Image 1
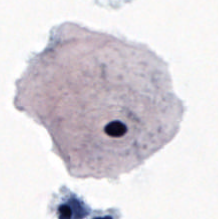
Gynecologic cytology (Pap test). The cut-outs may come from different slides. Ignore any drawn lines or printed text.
Finding: superficial squamous cell(s)
Category: normal cellular component
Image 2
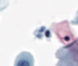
Finding: Trichomonas vaginalis
Category: organism
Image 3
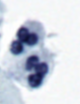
Finding: neutrophil(s)
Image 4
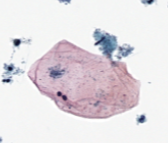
Finding: superficial squamous cell(s)
Category: normal cellular component
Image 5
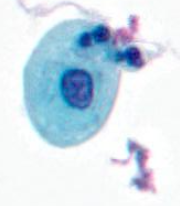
Finding: squamous metaplasia
Category: non-neoplastic finding
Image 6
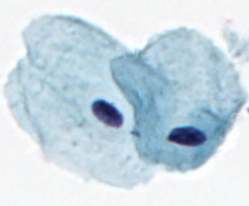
Finding: intermediate squamous cell(s)
Category: normal cellular component
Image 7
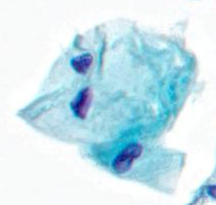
Finding: atypical squamous cells of undetermined significance (ASC-US)
Category: epithelial cell abnormality, squamous
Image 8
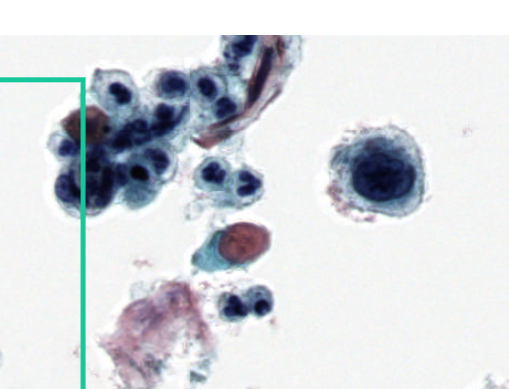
Finding: squamous cell carcinoma
Category: epithelial cell abnormality, squamous